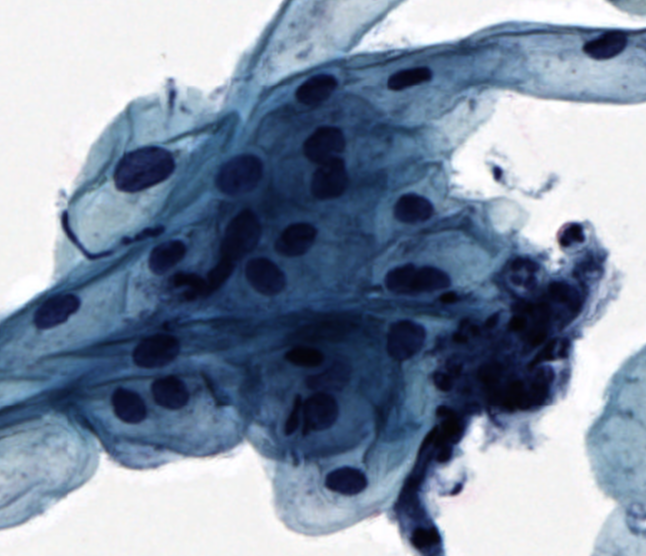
Papanicolaou-stained cervical cytology.
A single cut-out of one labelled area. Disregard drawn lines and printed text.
Read as intermediate squamous cell(s).